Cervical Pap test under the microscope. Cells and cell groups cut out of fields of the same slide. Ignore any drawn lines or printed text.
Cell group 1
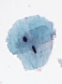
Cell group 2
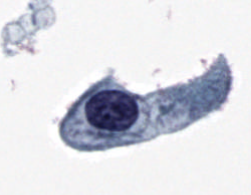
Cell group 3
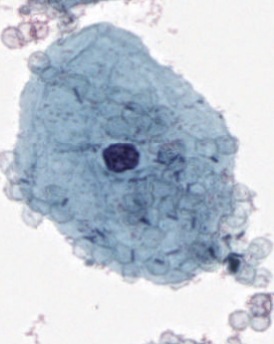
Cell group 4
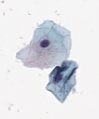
Cell group 1: intermediate squamous cell(s)
Cell group 2: endocervical glandular cell(s)
Cell group 3: intermediate squamous cell(s)
Cell group 4: intermediate squamous cell(s)